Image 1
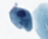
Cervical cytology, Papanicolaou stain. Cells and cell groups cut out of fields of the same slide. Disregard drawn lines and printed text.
This shows squamous metaplasia.
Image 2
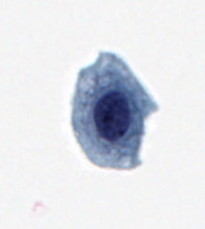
Squamous metaplasia.
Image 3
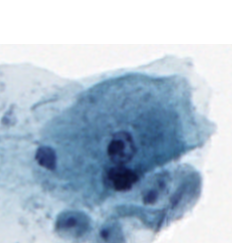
Read as intermediate squamous cell(s).
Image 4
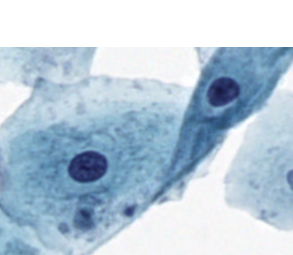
This shows intermediate squamous cell(s).
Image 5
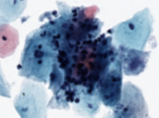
Read as shift in flora suggestive of bacterial vaginosis.
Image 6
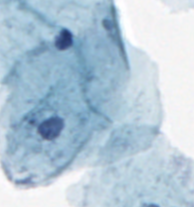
Interpretation: intermediate squamous cell(s).